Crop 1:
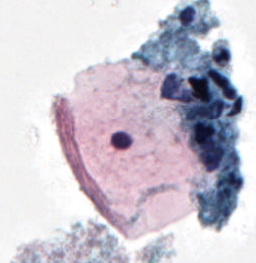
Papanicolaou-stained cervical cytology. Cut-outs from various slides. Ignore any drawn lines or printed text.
Finding: superficial squamous cell(s)
Category: normal cellular component
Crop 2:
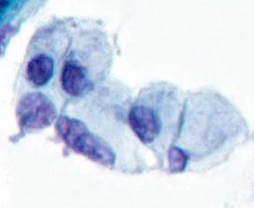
Finding: endocervical cell(s)
Category: normal cellular component
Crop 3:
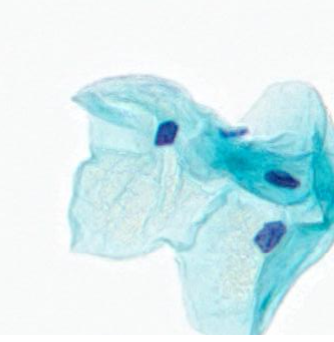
Finding: intermediate squamous cell(s)
Category: normal cellular component
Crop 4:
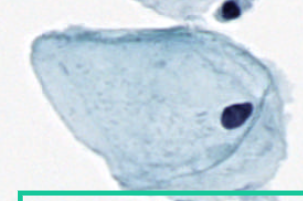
Finding: superficial squamous cell(s)
Category: normal cellular component
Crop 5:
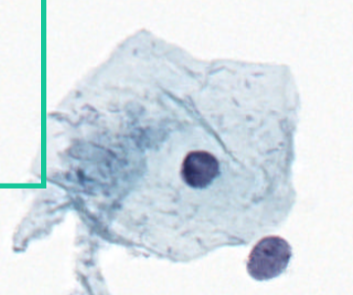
Finding: intermediate squamous cell(s)
Category: normal cellular component